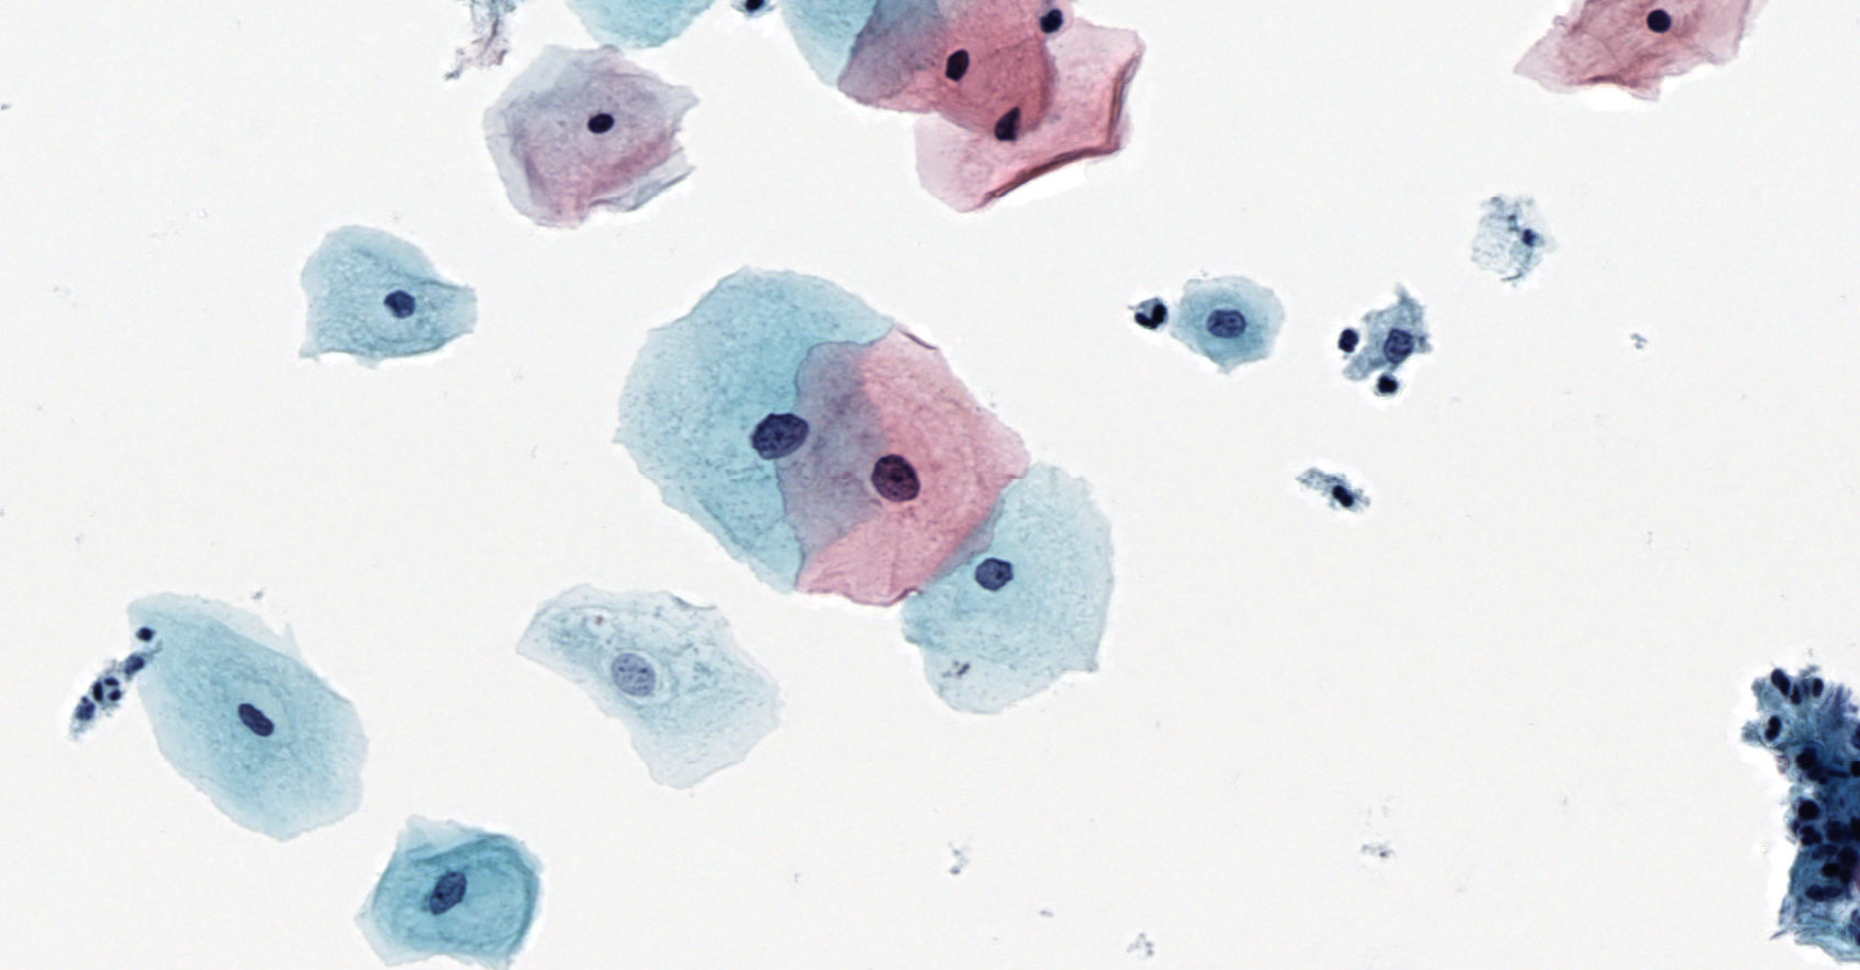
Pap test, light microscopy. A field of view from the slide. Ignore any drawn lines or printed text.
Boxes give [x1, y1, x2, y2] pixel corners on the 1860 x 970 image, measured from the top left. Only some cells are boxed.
Intermediate squamous cell(s) at [59, 579, 407, 839]
Intermediate squamous cell(s) at [267, 194, 522, 411]
Superficial squamous cell(s) at [452, 31, 697, 215]
Superficial squamous cell(s) at [914, 4, 1172, 203]
Squamous metaplasia at [1115, 249, 1317, 384]
Polymorphonuclear neutrophil(s) at [1258, 439, 1437, 572]
Polymorphonuclear neutrophil(s) at [1722, 638, 1855, 798]